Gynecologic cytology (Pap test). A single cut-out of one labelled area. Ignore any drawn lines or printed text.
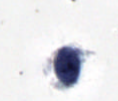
Interpretation: lymphocyte(s).